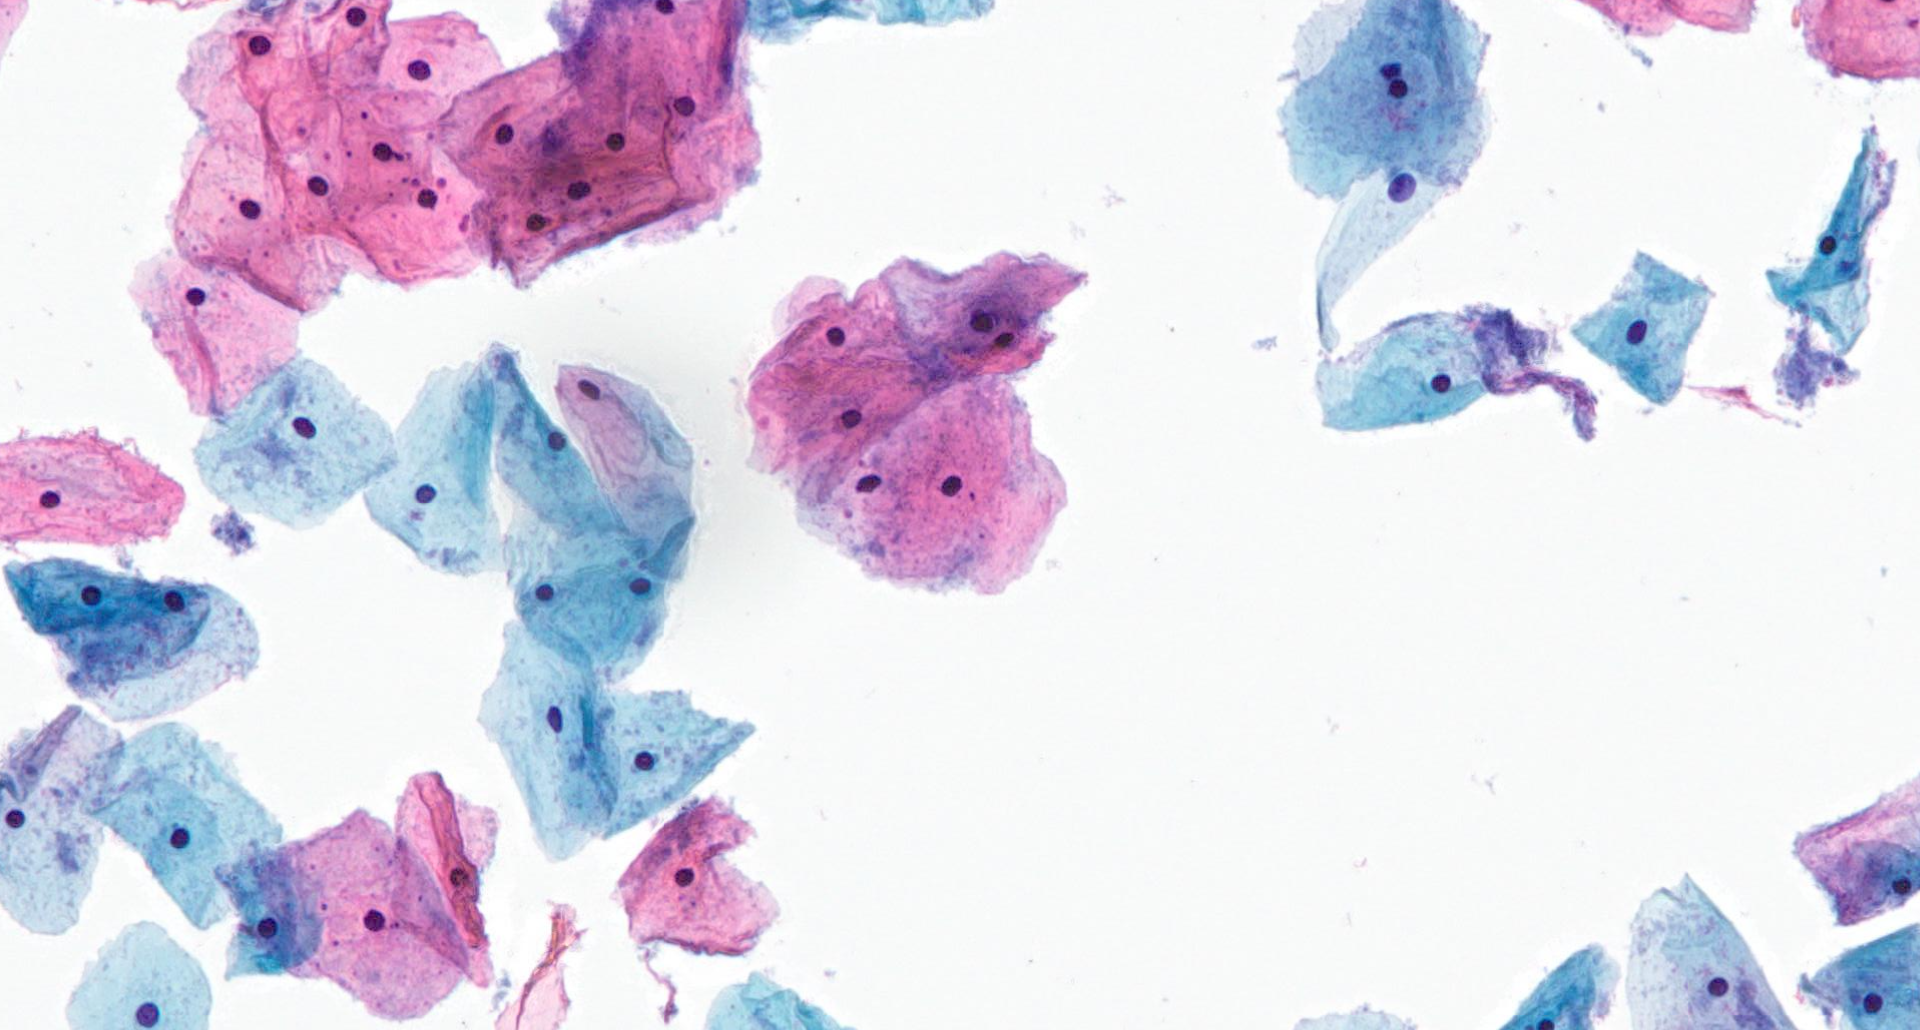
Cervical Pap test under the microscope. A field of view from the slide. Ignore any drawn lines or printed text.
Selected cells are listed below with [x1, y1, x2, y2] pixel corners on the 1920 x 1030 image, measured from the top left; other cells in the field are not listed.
1. Superficial squamous cell(s): [174, 348, 425, 562]
2. Superficial squamous cell(s): [706, 207, 1128, 637]
3. Superficial squamous cell(s): [1559, 207, 1720, 426]